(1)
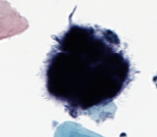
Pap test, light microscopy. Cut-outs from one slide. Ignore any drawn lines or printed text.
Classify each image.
This shows Actinomyces spp.
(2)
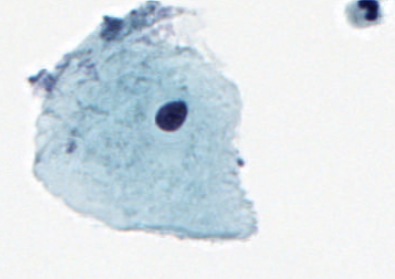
Interpretation: intermediate squamous cell(s).
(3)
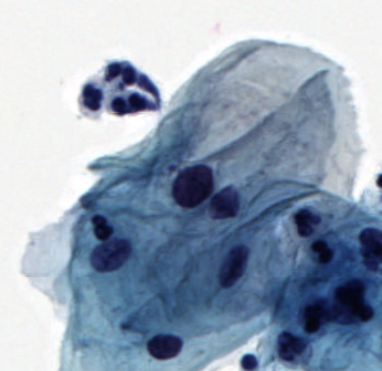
Intermediate squamous cell(s).
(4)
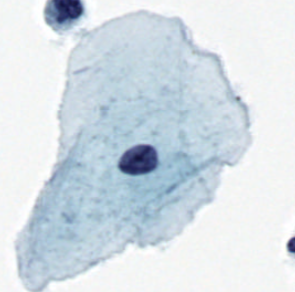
Intermediate squamous cell(s). Category: normal cellular component.